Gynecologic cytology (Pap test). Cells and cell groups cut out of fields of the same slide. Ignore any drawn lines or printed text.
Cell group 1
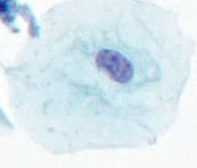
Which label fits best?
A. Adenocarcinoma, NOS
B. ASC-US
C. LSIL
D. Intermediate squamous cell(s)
D. Intermediate squamous cell(s)
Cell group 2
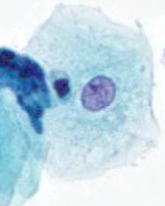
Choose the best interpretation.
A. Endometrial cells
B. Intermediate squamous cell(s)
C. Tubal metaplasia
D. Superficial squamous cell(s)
B. Intermediate squamous cell(s)